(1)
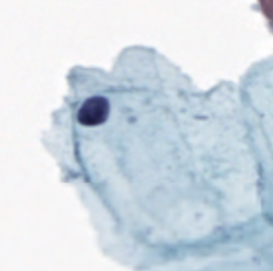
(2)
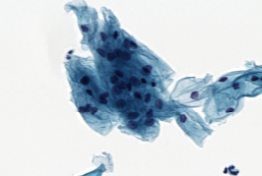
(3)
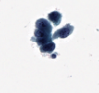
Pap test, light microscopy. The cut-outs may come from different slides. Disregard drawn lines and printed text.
Image 1: superficial squamous cell(s)
Image 2: intermediate squamous cell(s)
Image 3: ASC-H